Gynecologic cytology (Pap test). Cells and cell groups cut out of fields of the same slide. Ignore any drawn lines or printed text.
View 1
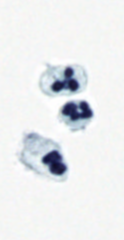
Interpretation: polymorphonuclear neutrophil(s).
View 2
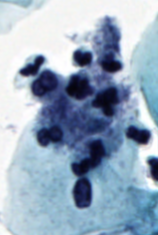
Interpretation: polymorphonuclear neutrophil(s).
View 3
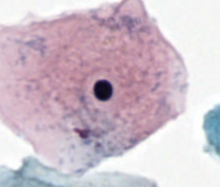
This shows superficial squamous cell(s).
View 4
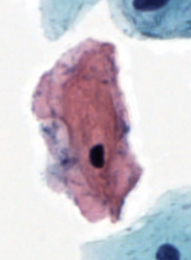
Superficial squamous cell(s). Category: normal cellular component.
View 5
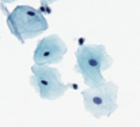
This shows intermediate squamous cell(s).